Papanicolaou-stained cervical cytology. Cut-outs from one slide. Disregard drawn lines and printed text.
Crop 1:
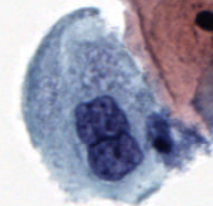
Finding: LSIL
Category: epithelial cell abnormality, squamous
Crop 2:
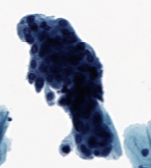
Finding: ASC-H
Category: epithelial cell abnormality, squamous